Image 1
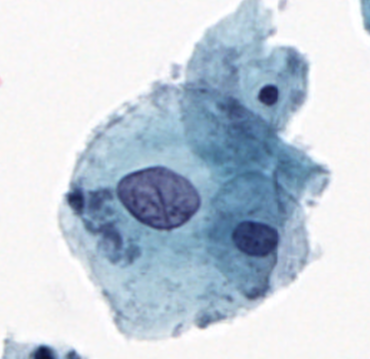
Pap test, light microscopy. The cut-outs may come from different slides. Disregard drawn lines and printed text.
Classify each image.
Seen here: atypical squamous cells of undetermined significance (ASC-US) (category: epithelial cell abnormality, squamous).
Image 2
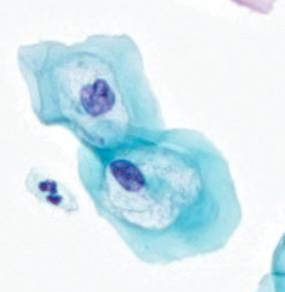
Read as low-grade squamous intraepithelial lesion (LSIL).
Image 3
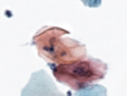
Interpretation: superficial squamous cell(s).
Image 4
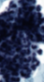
The finding here is polymorphonuclear neutrophil(s).
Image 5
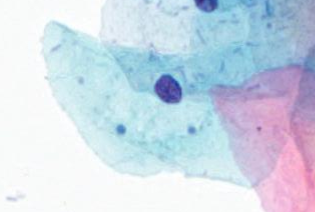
The finding here is intermediate squamous cell(s).
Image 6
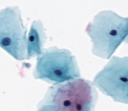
This shows intermediate squamous cell(s).